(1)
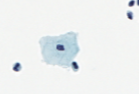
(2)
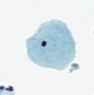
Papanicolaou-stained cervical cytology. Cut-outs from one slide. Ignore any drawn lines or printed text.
Image 1: intermediate squamous cell(s)
Image 2: intermediate squamous cell(s)